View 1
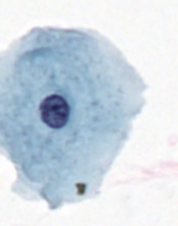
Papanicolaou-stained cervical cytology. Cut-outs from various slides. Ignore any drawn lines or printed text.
Intermediate squamous cell(s).
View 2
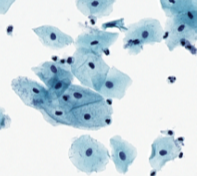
This shows intermediate squamous cell(s).
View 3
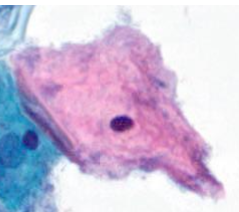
Superficial squamous cell(s). Category: normal cellular component.
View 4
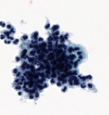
Interpretation: neutrophil(s).
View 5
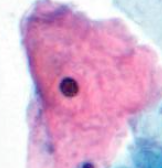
This shows superficial squamous cell(s).